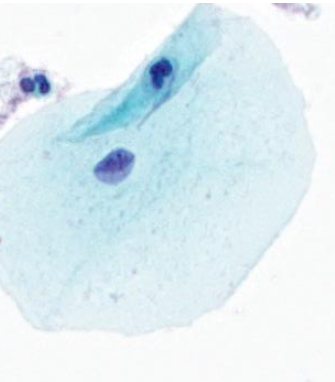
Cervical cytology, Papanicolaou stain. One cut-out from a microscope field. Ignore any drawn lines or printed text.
Seen here: intermediate squamous cell(s) (category: normal cellular component).